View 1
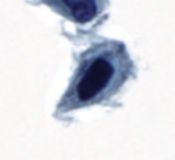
Pap test, light microscopy.
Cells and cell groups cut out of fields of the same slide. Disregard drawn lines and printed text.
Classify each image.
This shows ASC-H.
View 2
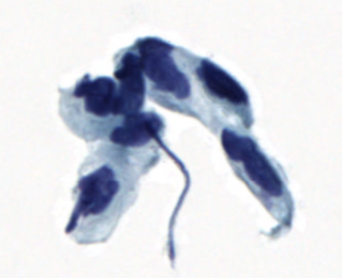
High-grade squamous intraepithelial lesion (HSIL).
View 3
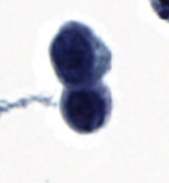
Seen here: high-grade squamous intraepithelial lesion (HSIL) (category: epithelial cell abnormality, squamous).
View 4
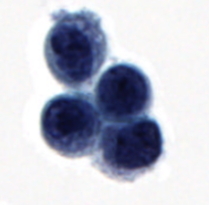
Interpretation: high-grade squamous intraepithelial lesion (HSIL).